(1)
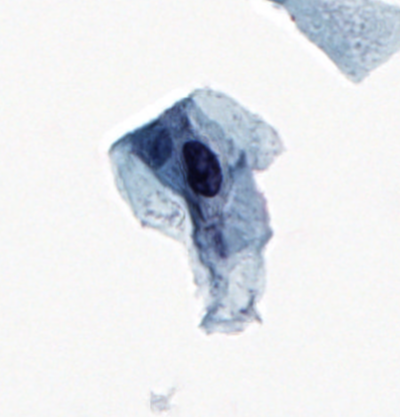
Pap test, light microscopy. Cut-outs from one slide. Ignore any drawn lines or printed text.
The finding here is atypical squamous cells of undetermined significance (ASC-US).
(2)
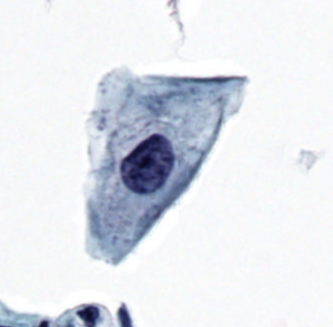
Interpretation: low-grade squamous intraepithelial lesion (LSIL).
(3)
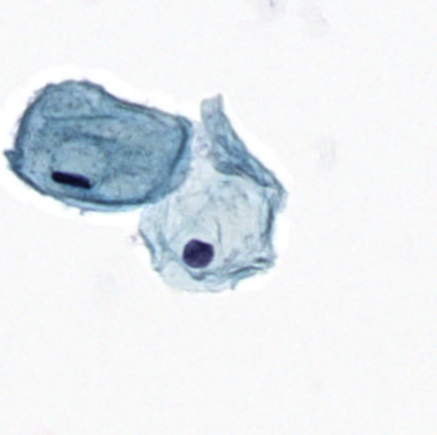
Read as intermediate squamous cell(s).
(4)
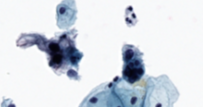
Low-grade squamous intraepithelial lesion (LSIL).
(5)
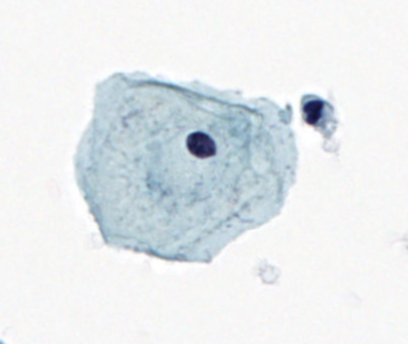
Interpretation: intermediate squamous cell(s).
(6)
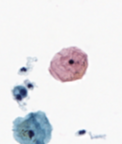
Superficial squamous cell(s).